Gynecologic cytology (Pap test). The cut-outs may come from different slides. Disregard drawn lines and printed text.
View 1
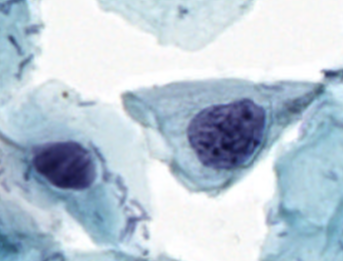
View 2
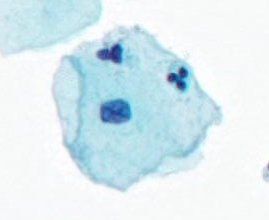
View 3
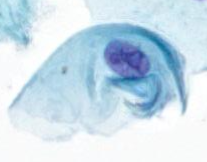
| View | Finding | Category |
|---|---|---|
| 1 | low-grade squamous intraepithelial lesion (LSIL) | epithelial cell abnormality, squamous |
| 2 | intermediate squamous cell(s) | normal cellular component |
| 3 | intermediate squamous cell(s) | normal cellular component |